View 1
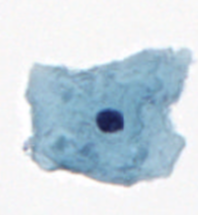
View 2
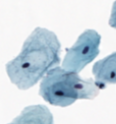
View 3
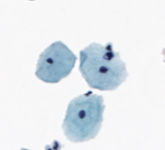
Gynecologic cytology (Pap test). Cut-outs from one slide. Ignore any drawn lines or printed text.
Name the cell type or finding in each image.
View 1: intermediate squamous cell(s)
View 2: intermediate squamous cell(s)
View 3: intermediate squamous cell(s)